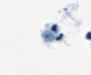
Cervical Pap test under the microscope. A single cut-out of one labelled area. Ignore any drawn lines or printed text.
Trichomonas vaginalis. Category: organism.